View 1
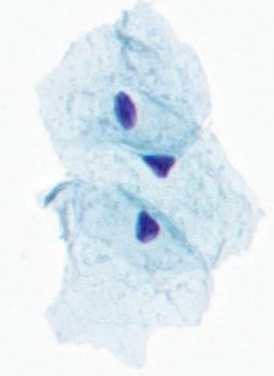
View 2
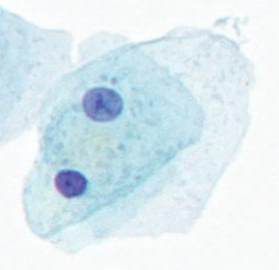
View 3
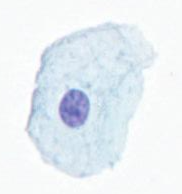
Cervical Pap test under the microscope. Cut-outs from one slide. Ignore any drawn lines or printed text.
{"view_1": "superficial squamous cell(s)", "view_2": "intermediate squamous cell(s)", "view_3": "intermediate squamous cell(s)"}